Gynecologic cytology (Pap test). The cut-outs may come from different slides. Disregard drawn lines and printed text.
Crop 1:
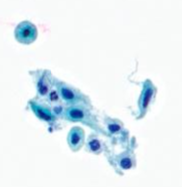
This shows parabasal cell(s).
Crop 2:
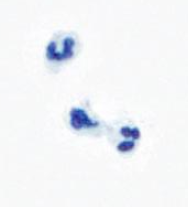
This shows polymorphonuclear neutrophil(s).
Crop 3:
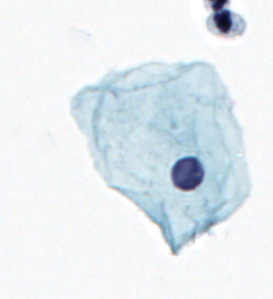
Seen here: intermediate squamous cell(s) (category: normal cellular component).